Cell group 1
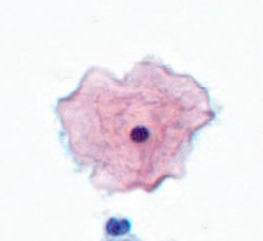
Cervical cytology, Papanicolaou stain.
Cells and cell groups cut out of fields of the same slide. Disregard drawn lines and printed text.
Superficial squamous cell(s).
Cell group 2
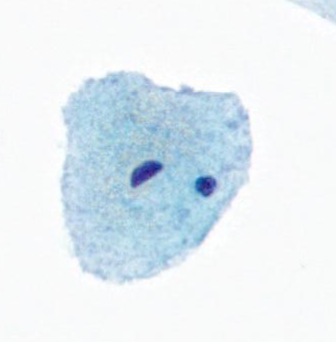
The finding here is superficial squamous cell(s).
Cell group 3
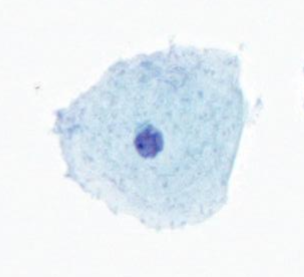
Intermediate squamous cell(s). Category: normal cellular component.
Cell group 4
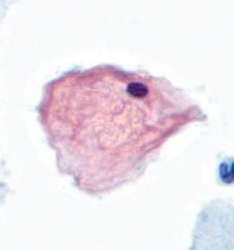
This shows superficial squamous cell(s).